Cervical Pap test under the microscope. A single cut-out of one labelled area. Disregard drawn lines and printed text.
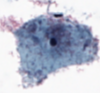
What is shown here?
This shows Gardnerella vaginalis (shift in flora suggestive of bacterial vaginosis).